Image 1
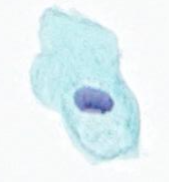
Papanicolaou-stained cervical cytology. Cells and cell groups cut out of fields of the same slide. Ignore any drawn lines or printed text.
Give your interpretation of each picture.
Read as intermediate squamous cell(s).
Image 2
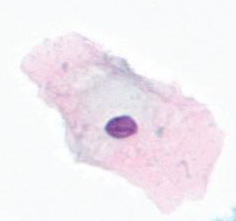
Seen here: superficial squamous cell(s) (category: normal cellular component).
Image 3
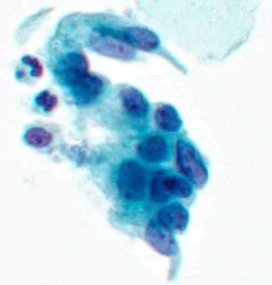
The finding here is endocervical cell(s).
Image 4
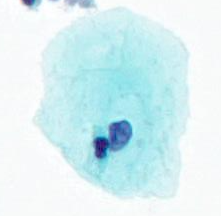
Intermediate squamous cell(s).
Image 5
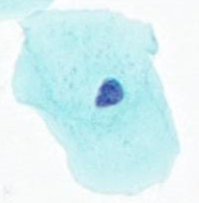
Intermediate squamous cell(s). Category: normal cellular component.